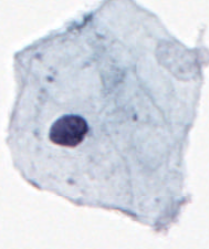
Cervical cytology, Papanicolaou stain.
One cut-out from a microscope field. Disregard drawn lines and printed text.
Finding: intermediate squamous cell(s)
Category: normal cellular component